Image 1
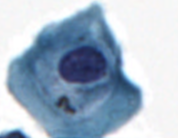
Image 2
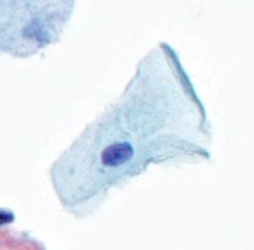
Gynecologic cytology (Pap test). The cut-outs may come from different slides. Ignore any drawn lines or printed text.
Image 1: squamous metaplasia
Image 2: intermediate squamous cell(s)